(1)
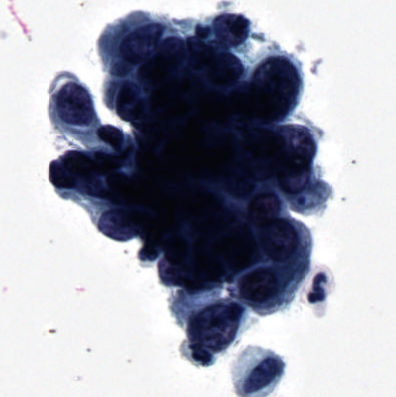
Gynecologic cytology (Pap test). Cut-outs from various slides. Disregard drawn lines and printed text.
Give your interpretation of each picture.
Interpretation: atypical glandular cells, favor neoplastic.
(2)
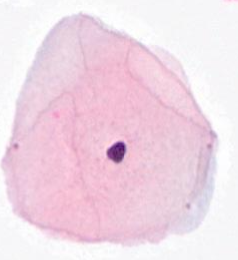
Superficial squamous cell(s). Category: normal cellular component.